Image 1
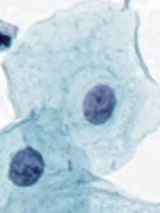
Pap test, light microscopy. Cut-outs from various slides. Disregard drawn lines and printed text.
The finding here is intermediate squamous cell(s).
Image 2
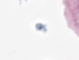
Trichomonas vaginalis.
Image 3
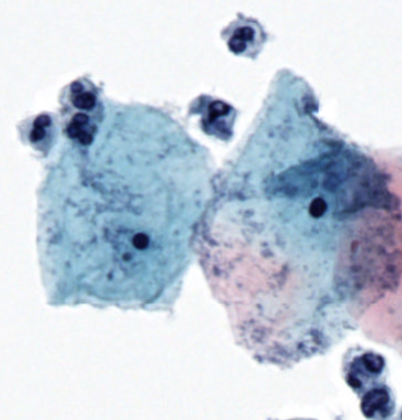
Interpretation: Gardnerella vaginalis (shift in flora suggestive of bacterial vaginosis).
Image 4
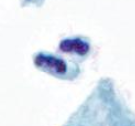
The finding here is polymorphonuclear neutrophil(s).
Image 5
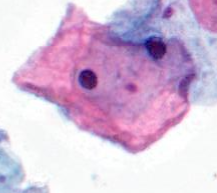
Superficial squamous cell(s).